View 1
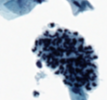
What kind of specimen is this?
Cervical Pap test under the microscope.
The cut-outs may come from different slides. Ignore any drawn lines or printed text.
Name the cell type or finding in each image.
Interpretation: neutrophil(s).
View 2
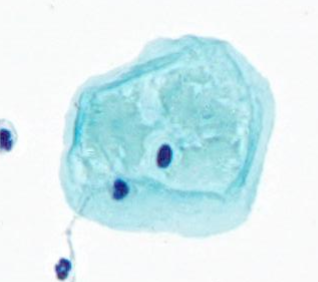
Interpretation: superficial squamous cell(s).
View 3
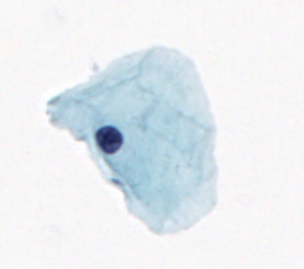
Intermediate squamous cell(s). Category: normal cellular component.
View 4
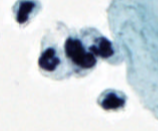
This shows neutrophil(s).
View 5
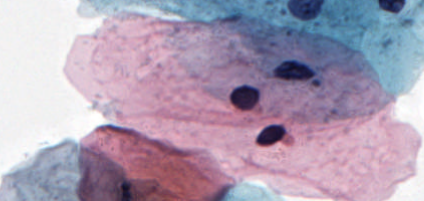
Interpretation: superficial squamous cell(s).
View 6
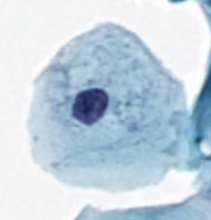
Read as intermediate squamous cell(s).
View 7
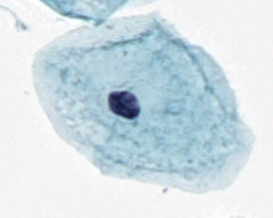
This shows intermediate squamous cell(s).
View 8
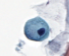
This shows squamous metaplasia.